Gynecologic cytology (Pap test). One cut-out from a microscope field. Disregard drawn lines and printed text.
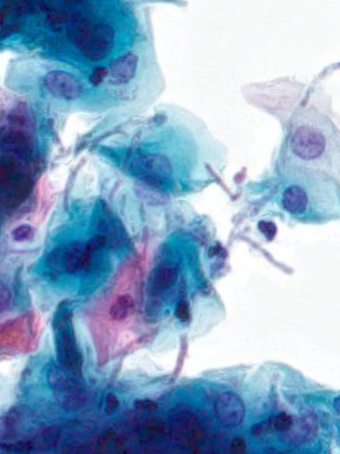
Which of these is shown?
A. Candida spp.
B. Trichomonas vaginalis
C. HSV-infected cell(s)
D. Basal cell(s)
A. Candida spp.